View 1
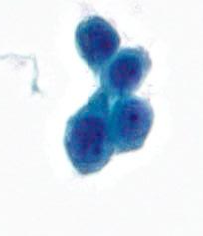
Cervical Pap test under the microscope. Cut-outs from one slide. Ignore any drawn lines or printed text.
Interpretation: atypical squamous cells, cannot exclude HSIL (ASC-H).
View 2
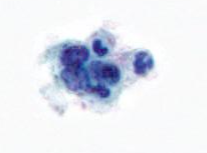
Histiocyte(s).
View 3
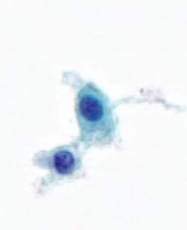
This shows atypical squamous cells, cannot exclude HSIL (ASC-H).
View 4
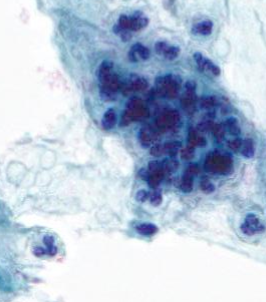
This shows polymorphonuclear neutrophil(s).
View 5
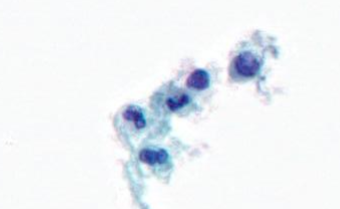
This shows polymorphonuclear neutrophil(s).
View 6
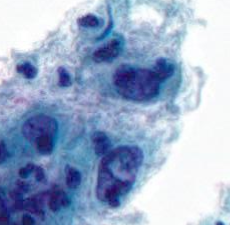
Squamous cell carcinoma (SCC).